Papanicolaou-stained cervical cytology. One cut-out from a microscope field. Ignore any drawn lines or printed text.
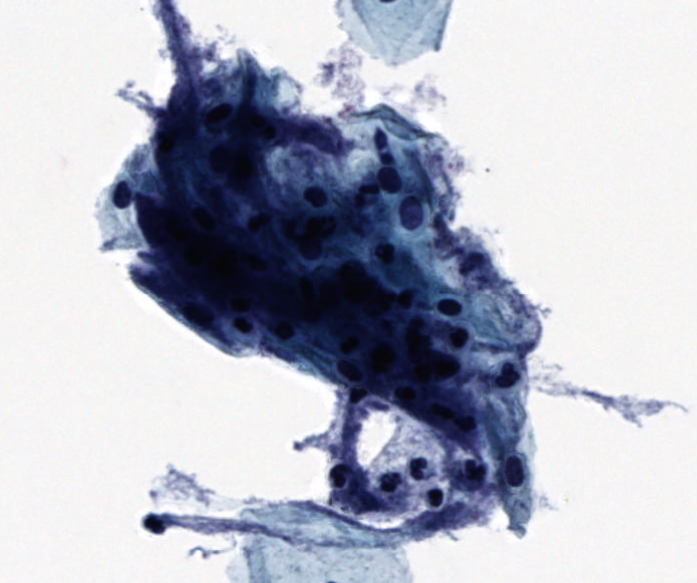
{"finding": "Gardnerella vaginalis", "category": "organism"}